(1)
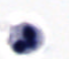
Cervical cytology, Papanicolaou stain.
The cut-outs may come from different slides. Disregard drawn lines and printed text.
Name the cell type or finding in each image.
Interpretation: polymorphonuclear neutrophil(s).
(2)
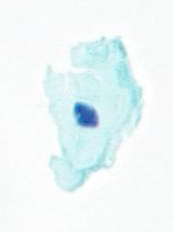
The finding here is intermediate squamous cell(s).
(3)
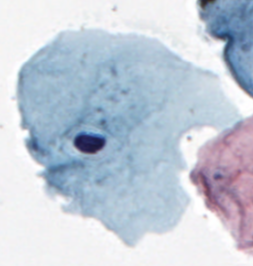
Interpretation: superficial squamous cell(s).
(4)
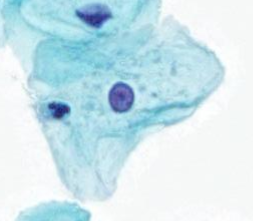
Intermediate squamous cell(s). Category: normal cellular component.
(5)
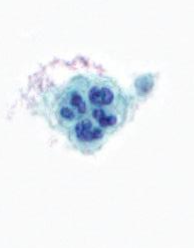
Interpretation: polymorphonuclear neutrophil(s).
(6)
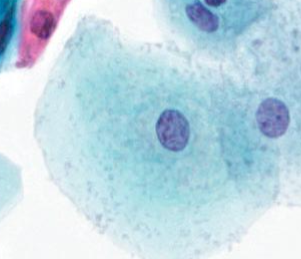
Intermediate squamous cell(s). Category: normal cellular component.
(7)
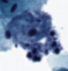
This shows Gardnerella vaginalis.
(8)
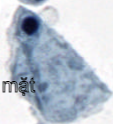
Intermediate squamous cell(s). Category: normal cellular component.